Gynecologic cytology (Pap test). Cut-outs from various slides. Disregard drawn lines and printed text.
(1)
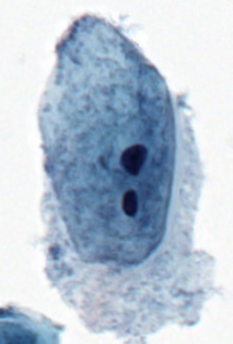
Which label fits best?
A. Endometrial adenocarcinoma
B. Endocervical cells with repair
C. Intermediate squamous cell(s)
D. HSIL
C. Intermediate squamous cell(s)
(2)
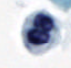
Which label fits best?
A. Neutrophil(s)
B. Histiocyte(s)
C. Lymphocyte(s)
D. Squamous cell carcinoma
A. Neutrophil(s)
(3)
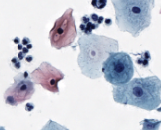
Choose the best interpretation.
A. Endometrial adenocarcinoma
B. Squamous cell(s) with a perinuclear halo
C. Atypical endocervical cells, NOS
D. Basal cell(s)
B. Squamous cell(s) with a perinuclear halo